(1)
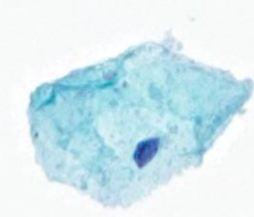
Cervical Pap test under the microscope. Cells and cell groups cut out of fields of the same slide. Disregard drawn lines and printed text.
The finding here is intermediate squamous cell(s).
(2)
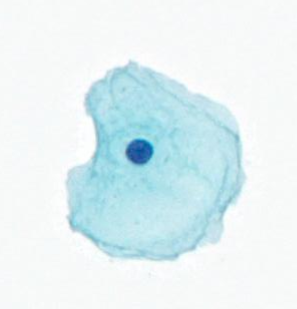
Seen here: intermediate squamous cell(s) (category: normal cellular component).
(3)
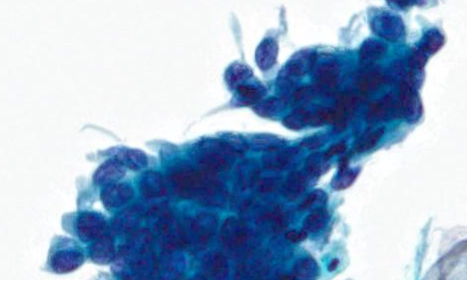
Seen here: endocervical cell(s) (category: normal cellular component).
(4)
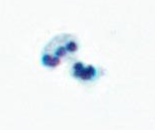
The finding here is polymorphonuclear neutrophil(s).
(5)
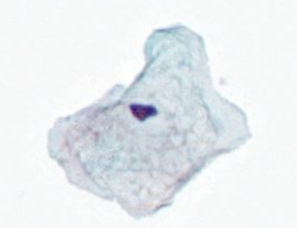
This shows superficial squamous cell(s).
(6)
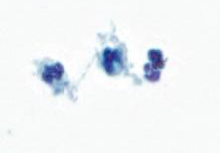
This shows polymorphonuclear neutrophil(s).